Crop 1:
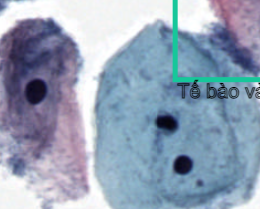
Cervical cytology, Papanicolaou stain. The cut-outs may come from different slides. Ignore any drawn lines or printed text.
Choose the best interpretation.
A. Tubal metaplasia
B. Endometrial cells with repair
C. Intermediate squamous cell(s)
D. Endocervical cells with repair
C. Intermediate squamous cell(s)
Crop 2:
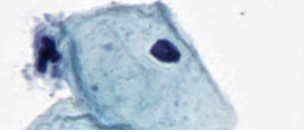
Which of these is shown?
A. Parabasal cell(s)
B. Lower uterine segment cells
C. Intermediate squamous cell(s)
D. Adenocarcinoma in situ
A. Parabasal cell(s)